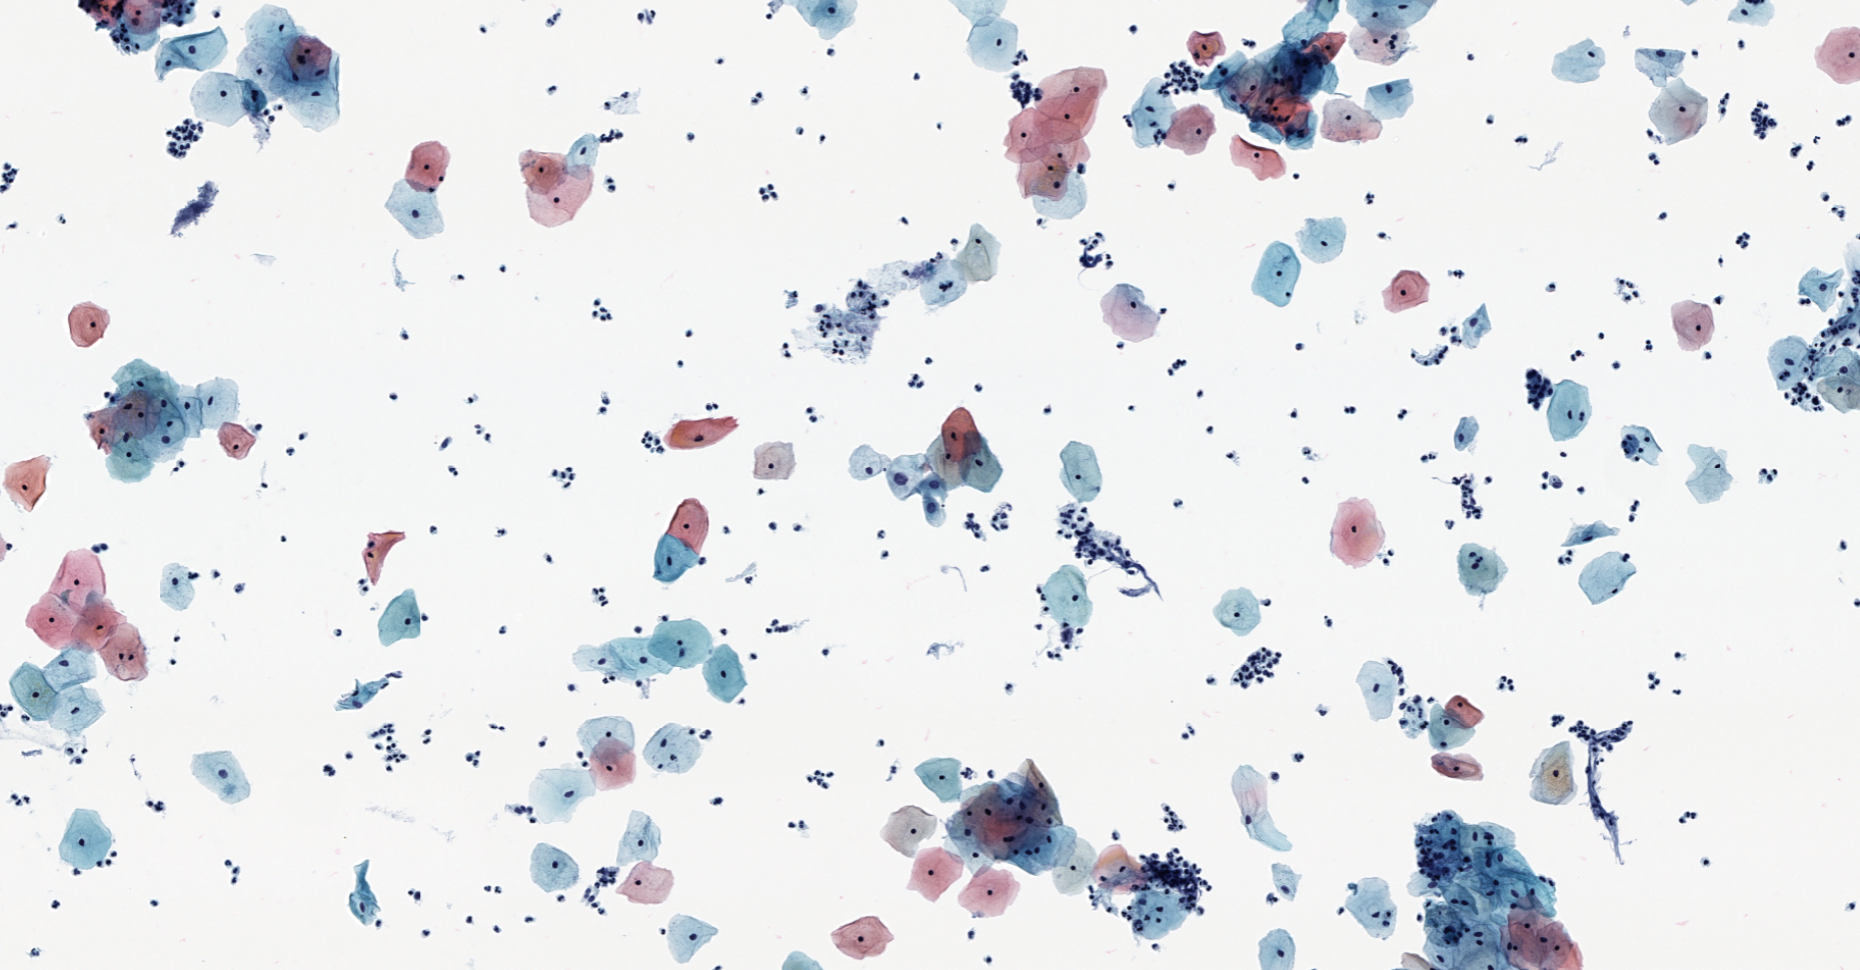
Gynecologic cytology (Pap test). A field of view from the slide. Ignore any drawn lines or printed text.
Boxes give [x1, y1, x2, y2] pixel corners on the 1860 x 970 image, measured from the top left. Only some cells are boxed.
1. Squamous metaplasia: [894, 464, 981, 549]